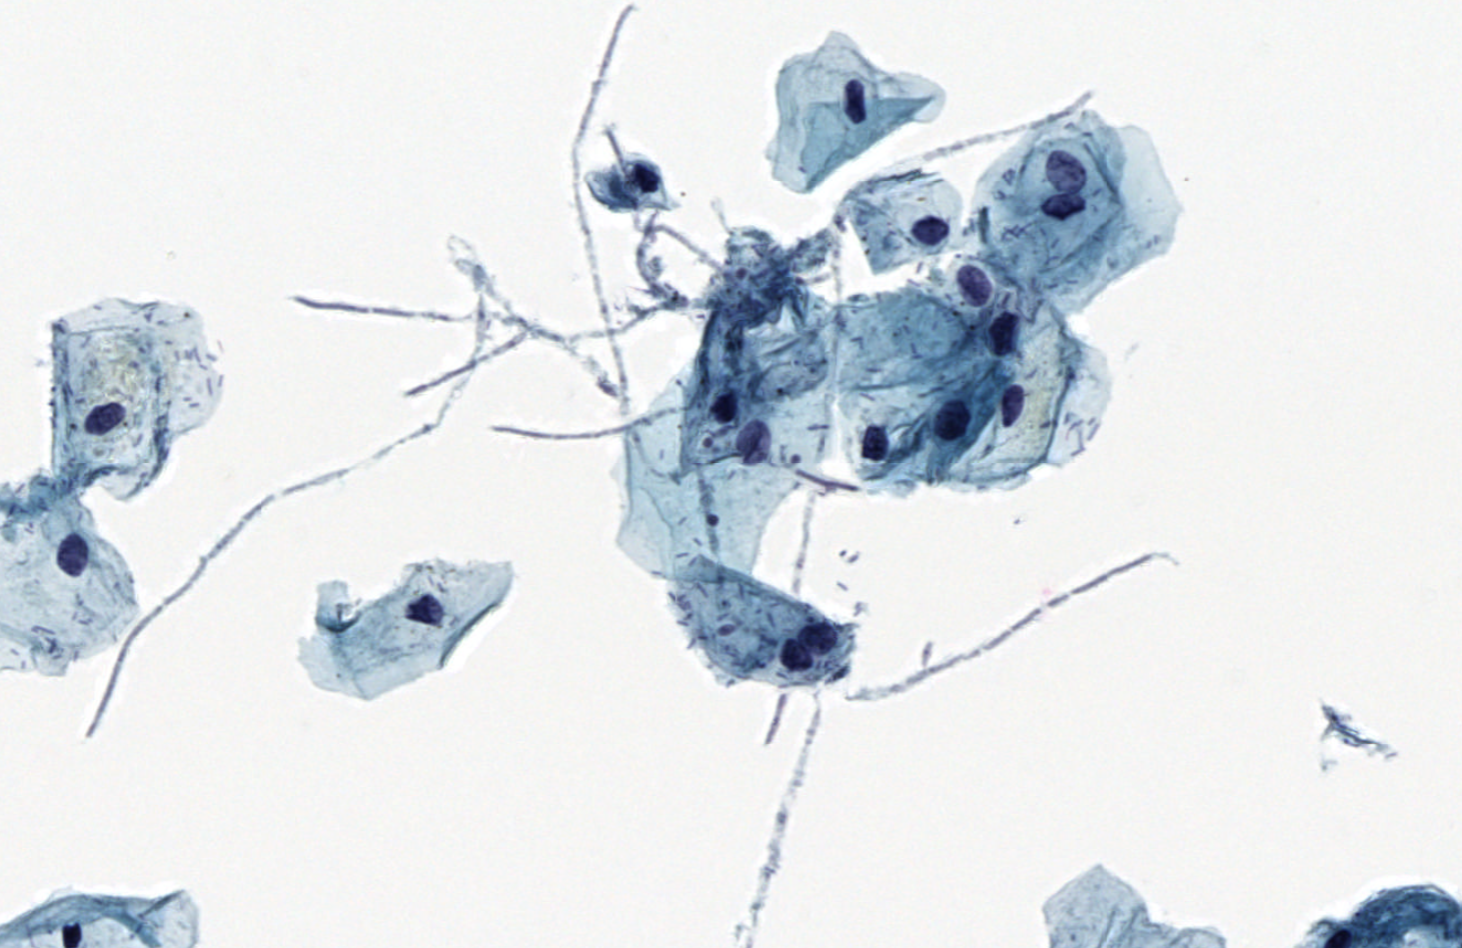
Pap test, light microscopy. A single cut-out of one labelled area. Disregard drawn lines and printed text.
Read as Candida spp.